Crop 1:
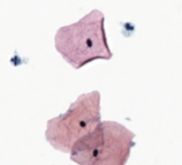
Gynecologic cytology (Pap test).
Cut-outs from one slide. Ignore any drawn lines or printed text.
Interpretation: superficial squamous cell(s).
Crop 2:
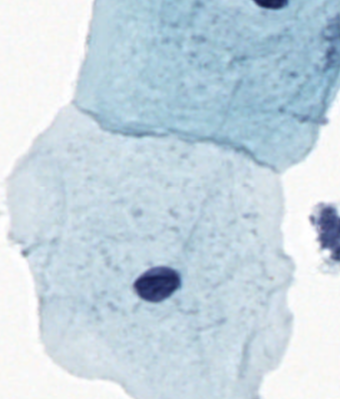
Seen here: intermediate squamous cell(s) (category: normal cellular component).
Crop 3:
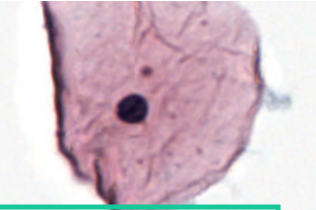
Superficial squamous cell(s). Category: normal cellular component.